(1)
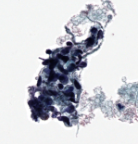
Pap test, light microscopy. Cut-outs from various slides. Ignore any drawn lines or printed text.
The finding here is HSIL.
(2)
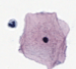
Interpretation: superficial squamous cell(s).
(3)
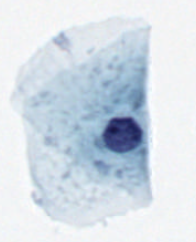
Read as intermediate squamous cell(s).
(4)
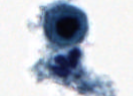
Basal cell(s). Category: normal cellular component.
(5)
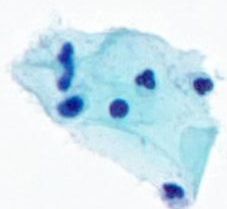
Read as superficial squamous cell(s).